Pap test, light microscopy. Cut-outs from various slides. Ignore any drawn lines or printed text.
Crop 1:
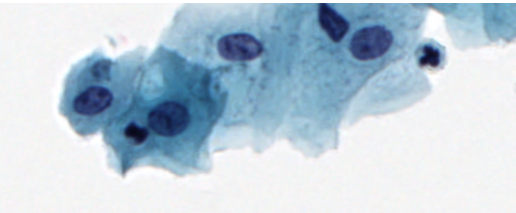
Read as intermediate squamous cell(s).
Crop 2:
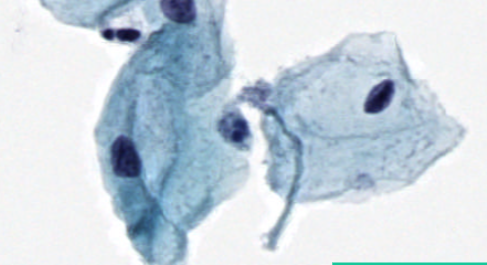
Intermediate squamous cell(s). Category: normal cellular component.